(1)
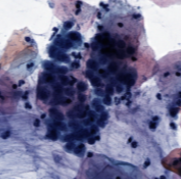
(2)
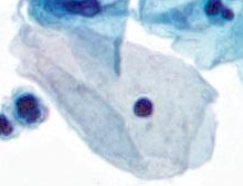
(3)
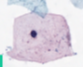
Pap test, light microscopy.
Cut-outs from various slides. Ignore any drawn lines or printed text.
{"image_1": "endocervical cell(s)", "image_2": "superficial squamous cell(s)", "image_3": "superficial squamous cell(s)"}